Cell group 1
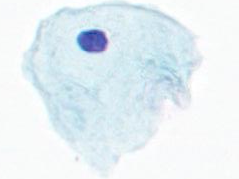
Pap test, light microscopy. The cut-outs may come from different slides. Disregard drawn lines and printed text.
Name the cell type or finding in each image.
Intermediate squamous cell(s). Category: normal cellular component.
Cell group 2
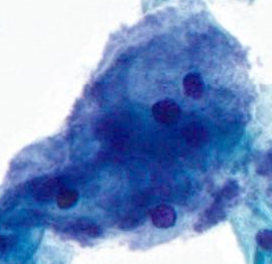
Gardnerella vaginalis.
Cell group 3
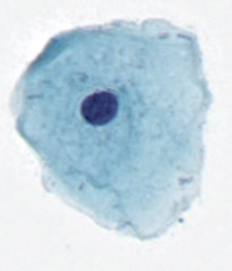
Intermediate squamous cell(s). Category: normal cellular component.
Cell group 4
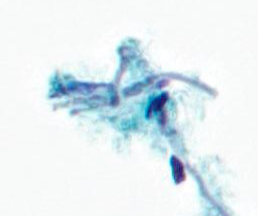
Fungal organisms morphologically consistent with Candida spp.
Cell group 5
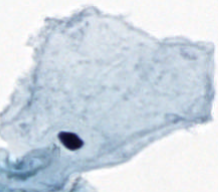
Seen here: superficial squamous cell(s) (category: normal cellular component).